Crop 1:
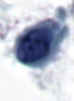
Cervical Pap test under the microscope.
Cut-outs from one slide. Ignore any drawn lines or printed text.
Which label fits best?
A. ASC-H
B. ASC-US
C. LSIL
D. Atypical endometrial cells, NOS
A. ASC-H
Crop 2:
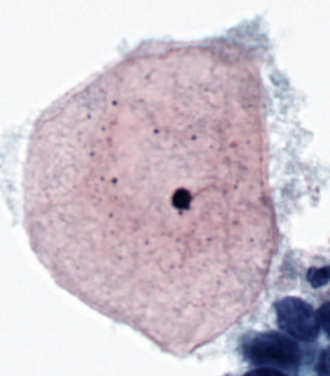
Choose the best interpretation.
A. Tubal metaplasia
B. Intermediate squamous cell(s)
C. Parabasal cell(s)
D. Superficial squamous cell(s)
D. Superficial squamous cell(s)